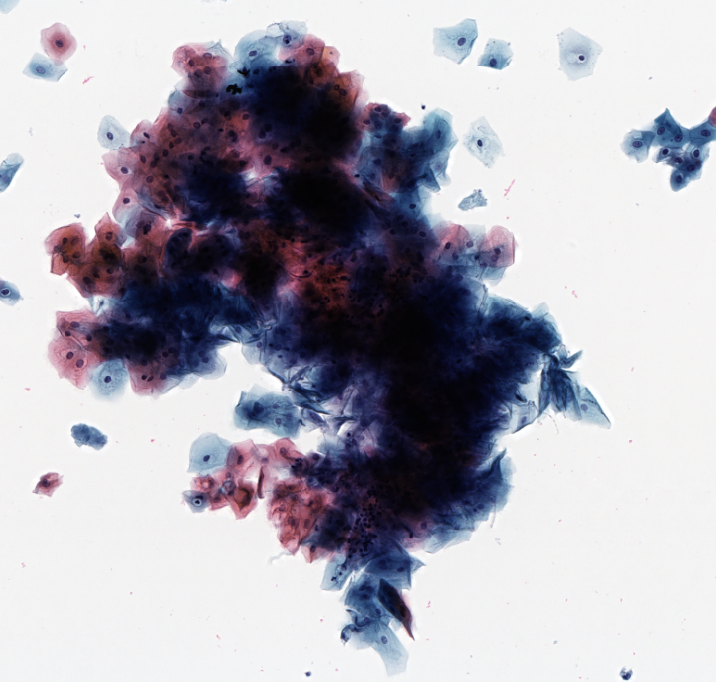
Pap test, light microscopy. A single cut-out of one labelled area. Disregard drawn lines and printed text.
Fungal organisms morphologically consistent with Candida spp. Category: organism.